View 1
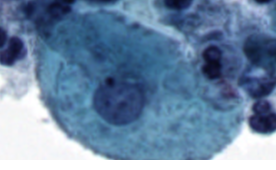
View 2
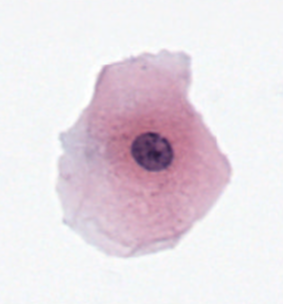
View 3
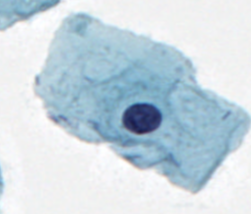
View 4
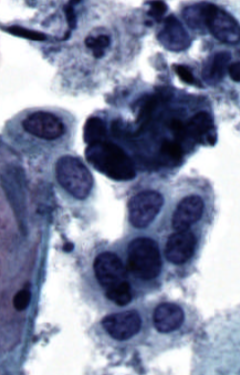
Papanicolaou-stained cervical cytology.
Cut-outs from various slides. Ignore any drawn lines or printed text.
View 1: squamous metaplasia
View 2: intermediate squamous cell(s)
View 3: intermediate squamous cell(s)
View 4: high-grade squamous intraepithelial lesion (HSIL)